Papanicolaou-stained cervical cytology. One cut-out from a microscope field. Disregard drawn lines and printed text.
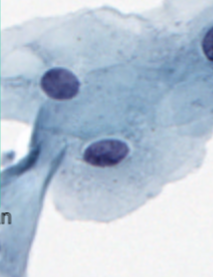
This shows intermediate squamous cell(s).